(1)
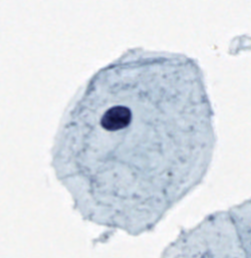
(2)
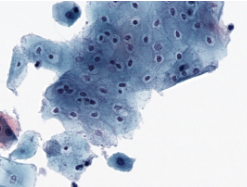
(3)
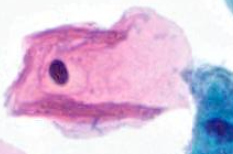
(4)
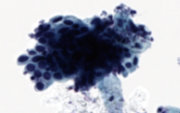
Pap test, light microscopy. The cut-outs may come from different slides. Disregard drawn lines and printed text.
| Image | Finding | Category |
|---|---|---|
| 1 | superficial squamous cell(s) | normal cellular component |
| 2 | squamous cell(s) with a perinuclear halo | - |
| 3 | superficial squamous cell(s) | normal cellular component |
| 4 | HSIL | epithelial cell abnormality, squamous |